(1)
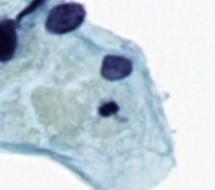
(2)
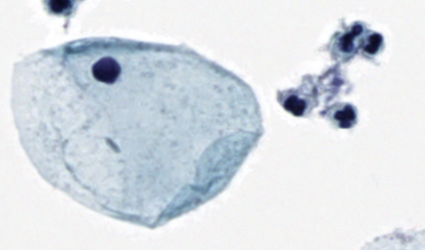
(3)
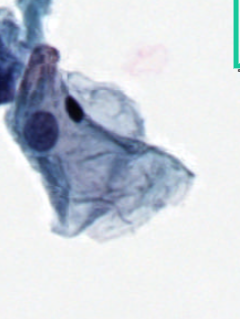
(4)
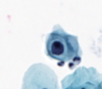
Gynecologic cytology (Pap test).
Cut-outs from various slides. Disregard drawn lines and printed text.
Image 1: intermediate squamous cell(s)
Image 2: superficial squamous cell(s)
Image 3: intermediate squamous cell(s)
Image 4: LSIL